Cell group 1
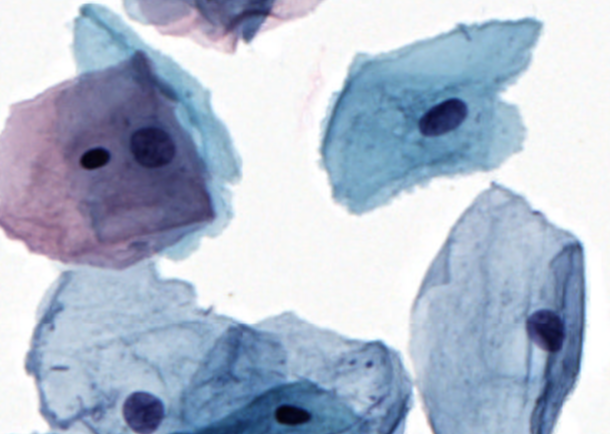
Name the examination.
Cervical Pap test under the microscope.
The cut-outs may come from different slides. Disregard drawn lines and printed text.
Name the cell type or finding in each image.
Read as intermediate squamous cell(s).
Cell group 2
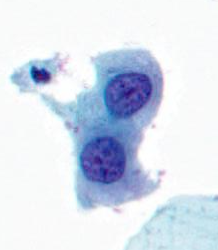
ASC-H. Category: epithelial cell abnormality, squamous.
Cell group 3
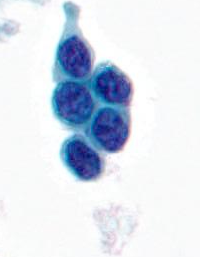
The finding here is HSIL.
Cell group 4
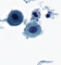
This shows parabasal cell(s).
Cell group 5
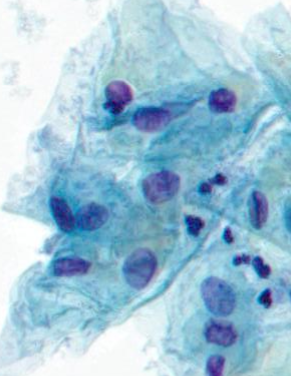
Interpretation: intermediate squamous cell(s).
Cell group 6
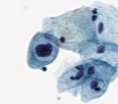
Read as ASC-H.
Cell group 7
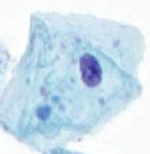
This shows intermediate squamous cell(s).
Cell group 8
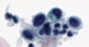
HSIL. Category: epithelial cell abnormality, squamous.